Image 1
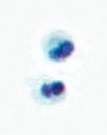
Gynecologic cytology (Pap test).
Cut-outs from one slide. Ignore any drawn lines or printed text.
This shows polymorphonuclear neutrophil(s).
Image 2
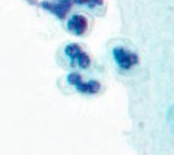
Read as polymorphonuclear neutrophil(s).
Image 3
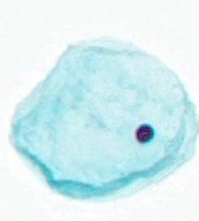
Read as superficial squamous cell(s).
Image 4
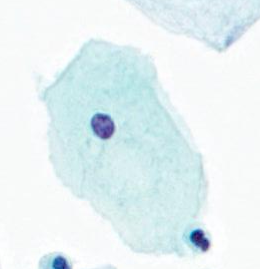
Superficial squamous cell(s).